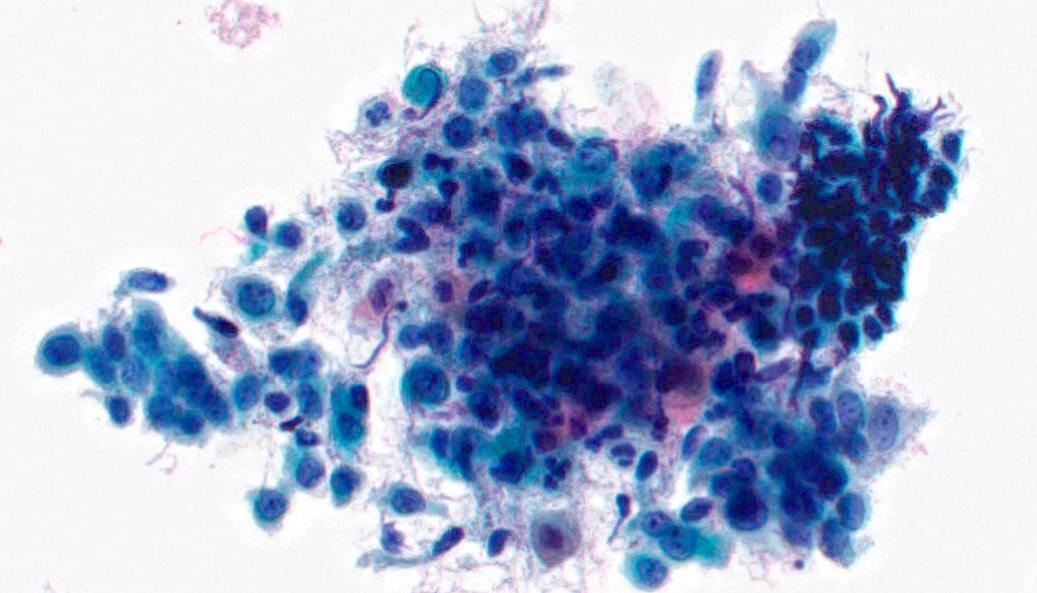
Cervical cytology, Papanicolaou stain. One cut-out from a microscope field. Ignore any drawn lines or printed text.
High-grade squamous intraepithelial lesion (HSIL).